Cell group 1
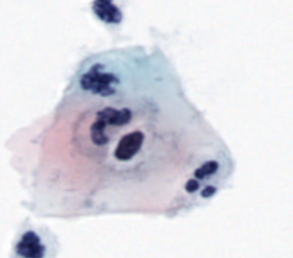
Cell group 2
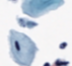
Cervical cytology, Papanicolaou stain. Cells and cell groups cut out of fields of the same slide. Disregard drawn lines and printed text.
Cell group 1: superficial squamous cell(s)
Cell group 2: Trichomonas vaginalis